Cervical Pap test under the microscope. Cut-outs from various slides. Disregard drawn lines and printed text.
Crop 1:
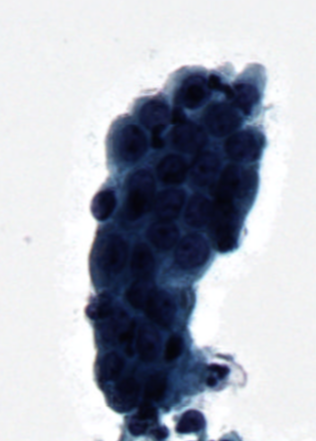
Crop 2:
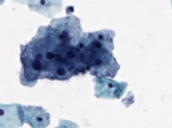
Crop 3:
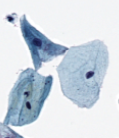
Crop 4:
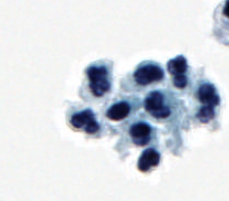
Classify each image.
Crop 1: endometrial cells
Crop 2: Gardnerella vaginalis
Crop 3: intermediate squamous cell(s)
Crop 4: neutrophil(s)